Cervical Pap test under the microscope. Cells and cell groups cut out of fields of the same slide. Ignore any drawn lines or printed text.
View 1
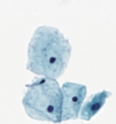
Superficial squamous cell(s). Category: normal cellular component.
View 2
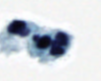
This shows polymorphonuclear neutrophil(s).
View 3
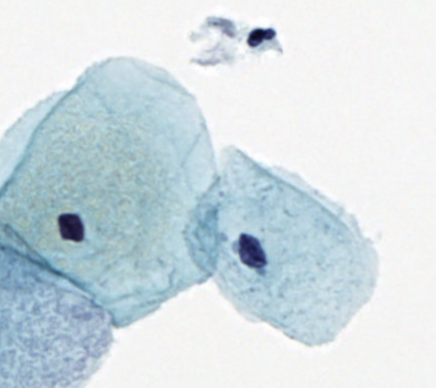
Superficial squamous cell(s). Category: normal cellular component.
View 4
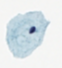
Read as intermediate squamous cell(s).
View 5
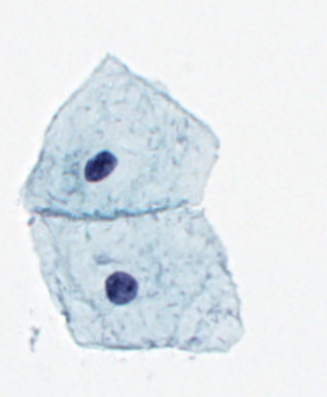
The finding here is intermediate squamous cell(s).
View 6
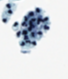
Read as polymorphonuclear neutrophil(s).